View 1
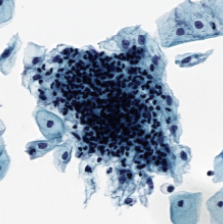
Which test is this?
Cervical cytology, Papanicolaou stain.
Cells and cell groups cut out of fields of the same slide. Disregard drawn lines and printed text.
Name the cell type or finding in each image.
The finding here is polymorphonuclear neutrophil(s).
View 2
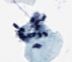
The finding here is polymorphonuclear neutrophil(s).
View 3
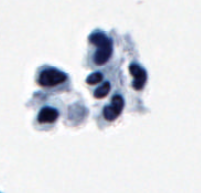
Polymorphonuclear neutrophil(s).
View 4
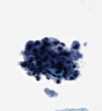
This shows polymorphonuclear neutrophil(s).
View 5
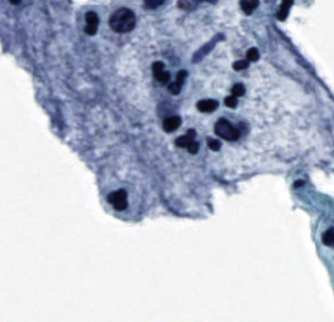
Interpretation: polymorphonuclear neutrophil(s).